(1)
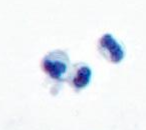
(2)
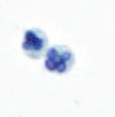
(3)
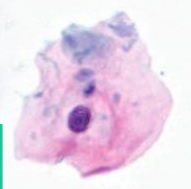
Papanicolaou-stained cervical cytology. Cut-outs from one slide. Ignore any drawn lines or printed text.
Image 1: polymorphonuclear neutrophil(s)
Image 2: polymorphonuclear neutrophil(s)
Image 3: squamous cell(s) with a perinuclear halo